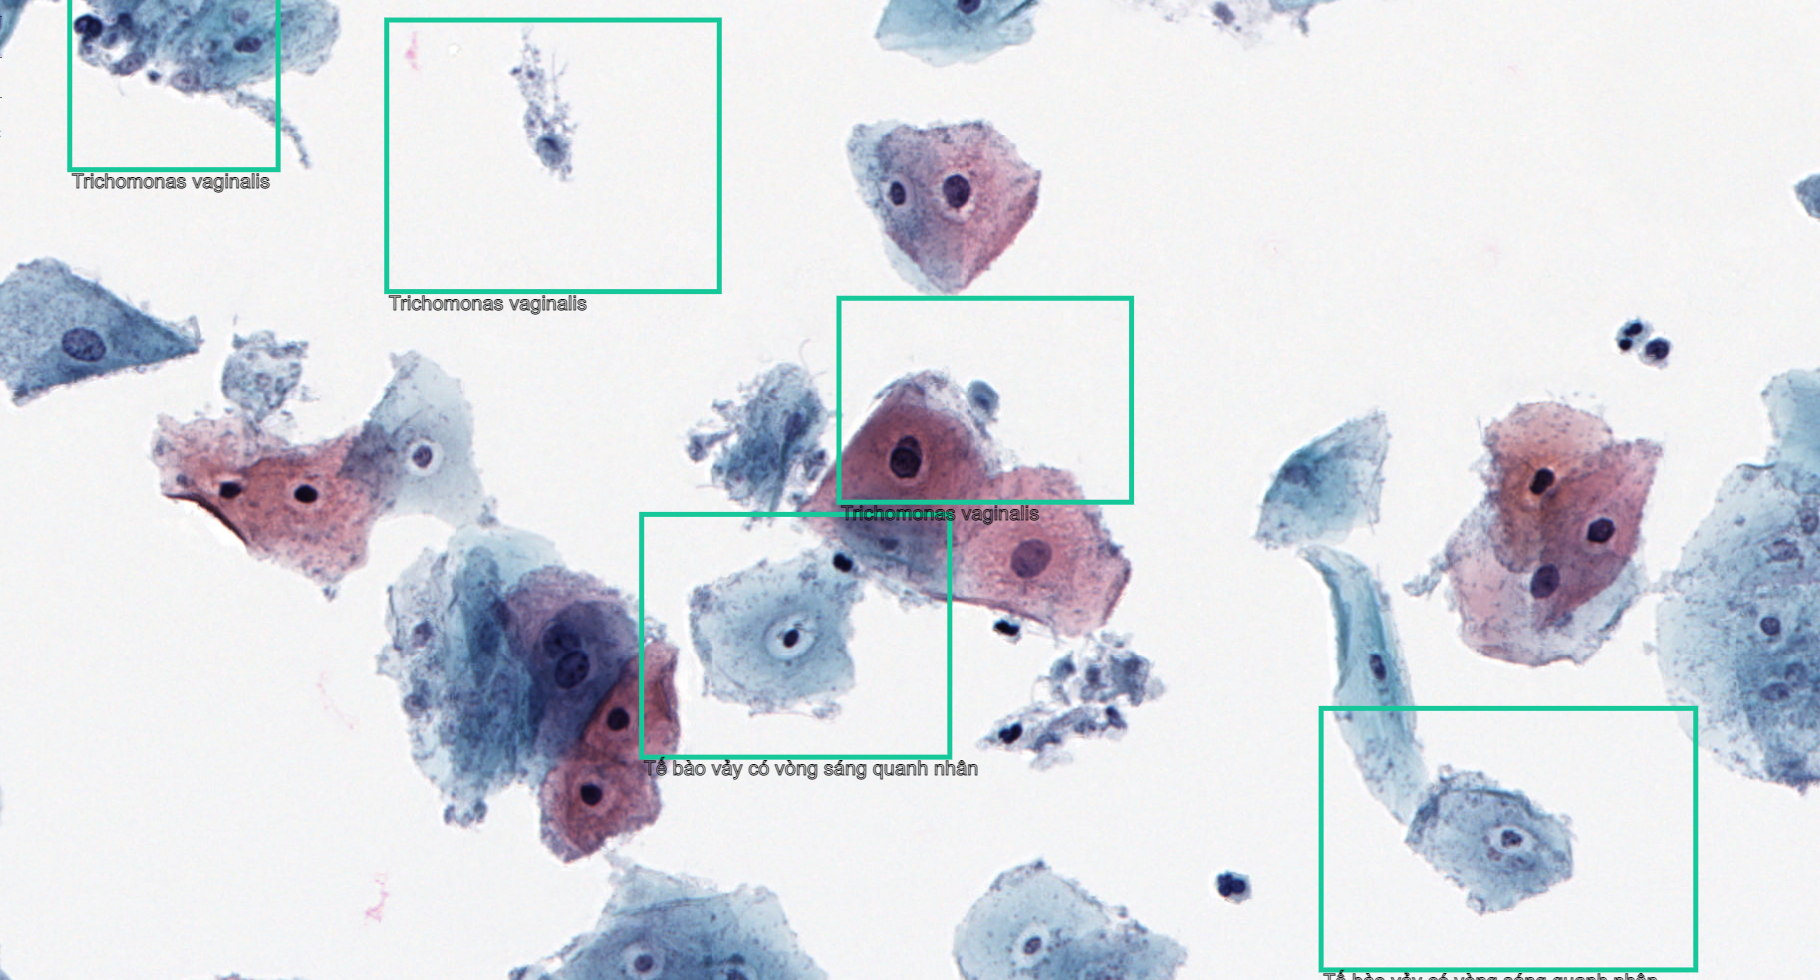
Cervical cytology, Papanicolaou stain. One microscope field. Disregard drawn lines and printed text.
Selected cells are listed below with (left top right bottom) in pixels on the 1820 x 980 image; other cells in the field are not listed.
- (70 0 278 170): Trichomonas vaginalis
- (289 347 562 570): squamous cell(s) with a perinuclear halo
- (387 20 719 292): Trichomonas vaginalis
- (642 514 950 757): squamous cell(s) with a perinuclear halo
- (839 298 1132 502): Trichomonas vaginalis
- (1321 708 1696 970): squamous cell(s) with a perinuclear halo